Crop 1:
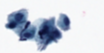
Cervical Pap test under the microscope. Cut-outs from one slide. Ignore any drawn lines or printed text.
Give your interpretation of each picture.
Squamous metaplasia.
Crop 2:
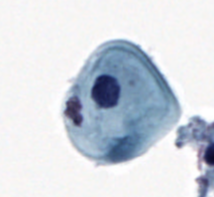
Squamous metaplasia. Category: non-neoplastic finding.
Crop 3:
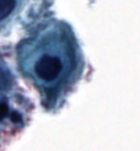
Read as atypical squamous cells of undetermined significance (ASC-US).
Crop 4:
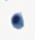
Squamous metaplasia.
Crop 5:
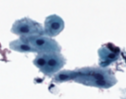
Read as squamous metaplasia.
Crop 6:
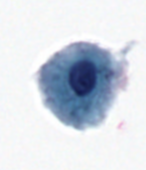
Squamous metaplasia. Category: non-neoplastic finding.